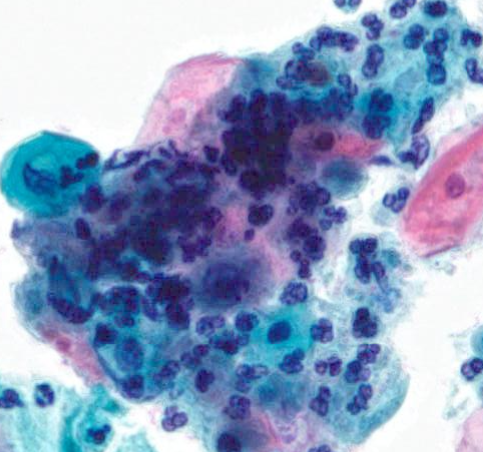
Cervical cytology, Papanicolaou stain.
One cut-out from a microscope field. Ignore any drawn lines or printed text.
Read as polymorphonuclear neutrophil(s).